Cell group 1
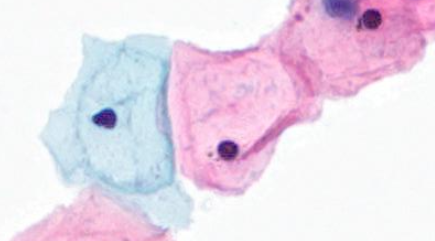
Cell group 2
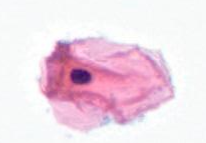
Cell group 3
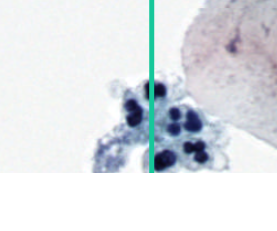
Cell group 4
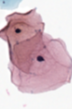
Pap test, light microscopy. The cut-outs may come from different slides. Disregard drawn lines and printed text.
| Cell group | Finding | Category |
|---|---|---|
| 1 | superficial squamous cell(s) | normal cellular component |
| 2 | superficial squamous cell(s) | normal cellular component |
| 3 | polymorphonuclear neutrophil(s) | - |
| 4 | superficial squamous cell(s) | normal cellular component |